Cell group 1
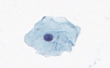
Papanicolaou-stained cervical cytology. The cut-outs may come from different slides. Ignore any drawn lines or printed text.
Finding: intermediate squamous cell(s)
Category: normal cellular component
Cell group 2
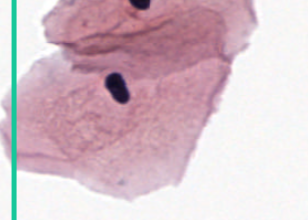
Finding: superficial squamous cell(s)
Category: normal cellular component
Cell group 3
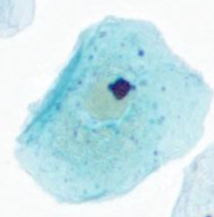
Finding: superficial squamous cell(s)
Category: normal cellular component
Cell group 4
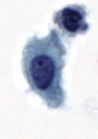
Finding: low-grade squamous intraepithelial lesion (LSIL)
Category: epithelial cell abnormality, squamous